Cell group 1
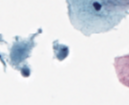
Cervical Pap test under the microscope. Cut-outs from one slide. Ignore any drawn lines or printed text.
Read as Trichomonas vaginalis.
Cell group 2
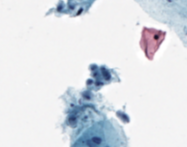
Read as Trichomonas vaginalis.
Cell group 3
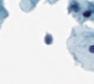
Read as Trichomonas vaginalis.
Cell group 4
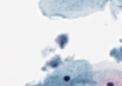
Trichomonas vaginalis.
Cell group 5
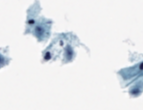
Read as Trichomonas vaginalis.
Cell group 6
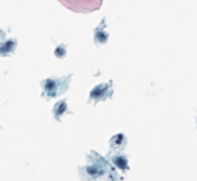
Read as Trichomonas vaginalis.